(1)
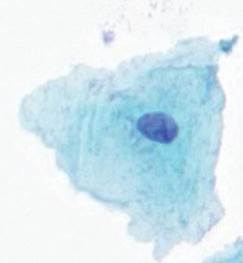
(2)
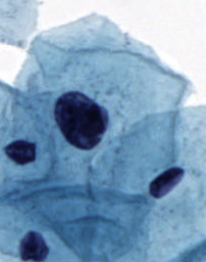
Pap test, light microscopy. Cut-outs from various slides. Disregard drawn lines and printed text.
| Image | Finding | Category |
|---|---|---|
| 1 | intermediate squamous cell(s) | normal cellular component |
| 2 | low-grade squamous intraepithelial lesion (LSIL) | epithelial cell abnormality, squamous |